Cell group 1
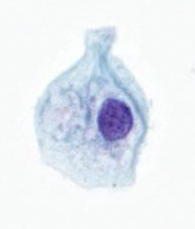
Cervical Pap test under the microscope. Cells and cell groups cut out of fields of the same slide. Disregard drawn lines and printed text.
ASC-US.
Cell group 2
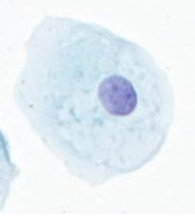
The finding here is intermediate squamous cell(s).